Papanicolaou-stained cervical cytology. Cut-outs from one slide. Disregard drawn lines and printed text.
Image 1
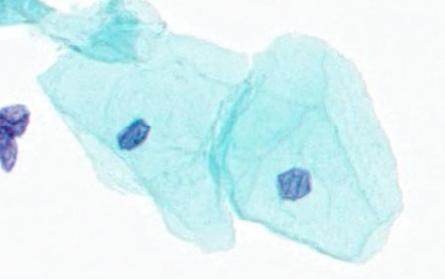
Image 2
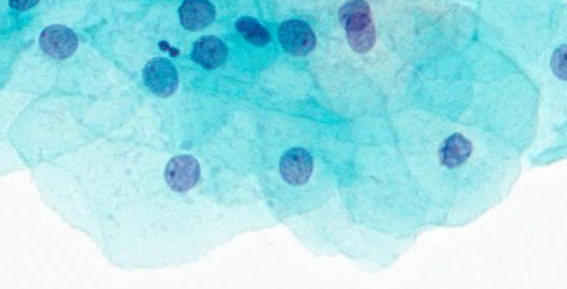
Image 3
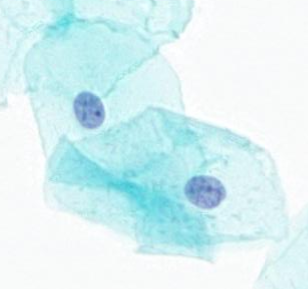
Image 1: intermediate squamous cell(s)
Image 2: intermediate squamous cell(s)
Image 3: intermediate squamous cell(s)